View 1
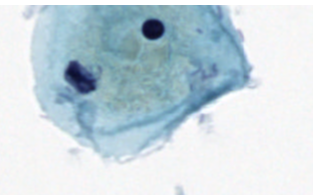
Gynecologic cytology (Pap test).
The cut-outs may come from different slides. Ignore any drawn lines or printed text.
Seen here: superficial squamous cell(s) (category: normal cellular component).
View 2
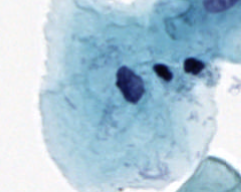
Intermediate squamous cell(s). Category: normal cellular component.
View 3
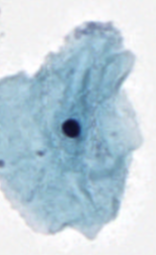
Read as superficial squamous cell(s).